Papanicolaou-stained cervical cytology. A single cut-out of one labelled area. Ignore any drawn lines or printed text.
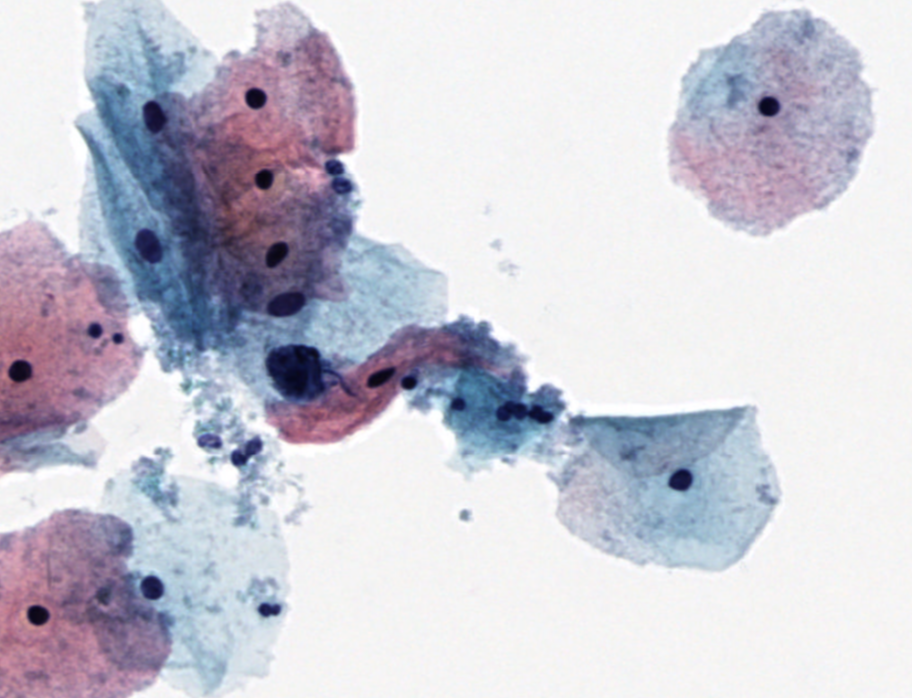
Read as shift in flora suggestive of bacterial vaginosis.